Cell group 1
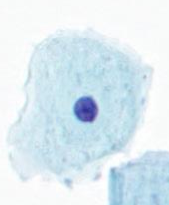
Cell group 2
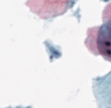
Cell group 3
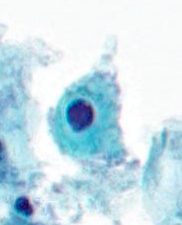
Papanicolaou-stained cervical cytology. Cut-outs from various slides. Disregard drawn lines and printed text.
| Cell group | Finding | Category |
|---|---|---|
| 1 | intermediate squamous cell(s) | normal cellular component |
| 2 | Trichomonas vaginalis | organism |
| 3 | parabasal cell(s) | normal cellular component |